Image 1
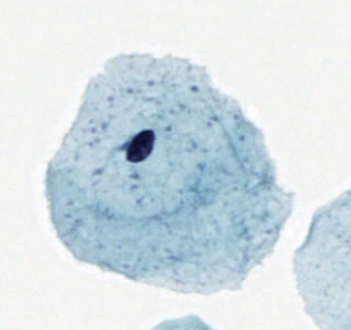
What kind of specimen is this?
Gynecologic cytology (Pap test).
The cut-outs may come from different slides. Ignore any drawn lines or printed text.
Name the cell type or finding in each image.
Interpretation: superficial squamous cell(s).
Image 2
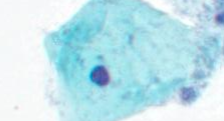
This shows intermediate squamous cell(s).
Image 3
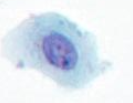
Squamous metaplasia.
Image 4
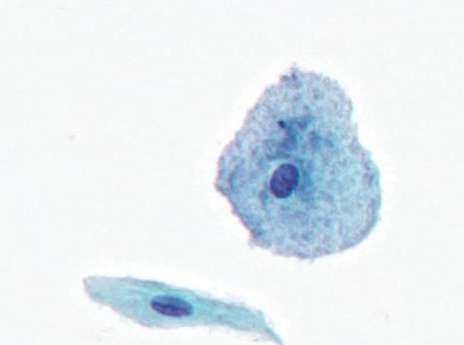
This shows Gardnerella vaginalis (shift in flora suggestive of bacterial vaginosis).
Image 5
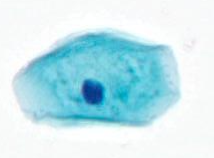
Interpretation: superficial squamous cell(s).
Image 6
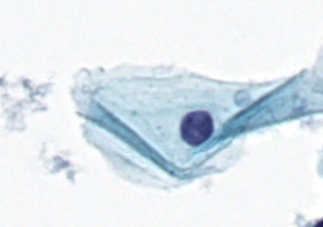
This shows intermediate squamous cell(s).